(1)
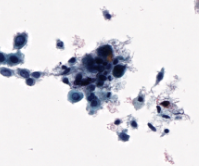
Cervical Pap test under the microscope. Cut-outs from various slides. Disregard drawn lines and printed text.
{"finding": "HSIL", "category": "epithelial cell abnormality, squamous"}
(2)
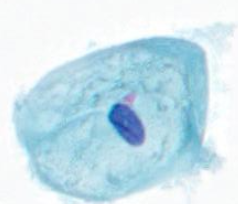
{"finding": "intermediate squamous cell(s)", "category": "normal cellular component"}
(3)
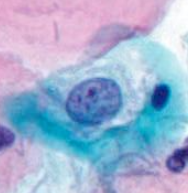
{"finding": "LSIL", "category": "epithelial cell abnormality, squamous"}
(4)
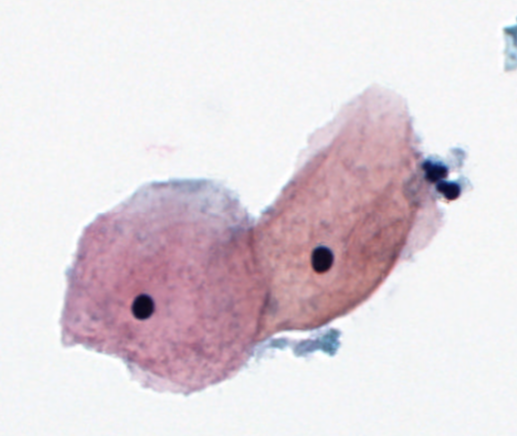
{"finding": "Gardnerella vaginalis", "category": "organism"}
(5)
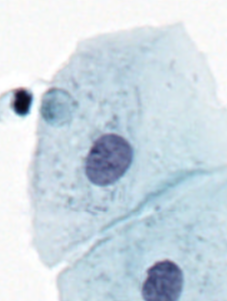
{"finding": "intermediate squamous cell(s)", "category": "normal cellular component"}
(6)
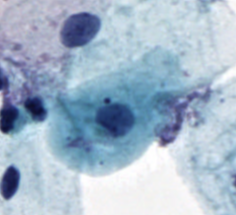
{"finding": "squamous metaplasia", "category": "non-neoplastic finding"}